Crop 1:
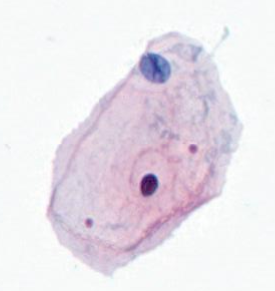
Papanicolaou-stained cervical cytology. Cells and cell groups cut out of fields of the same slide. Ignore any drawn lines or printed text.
Finding: superficial squamous cell(s)
Category: normal cellular component
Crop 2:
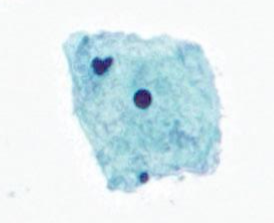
Finding: superficial squamous cell(s)
Category: normal cellular component
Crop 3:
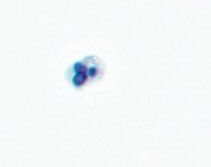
Finding: polymorphonuclear neutrophil(s)